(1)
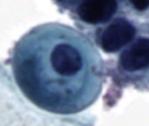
Papanicolaou-stained cervical cytology.
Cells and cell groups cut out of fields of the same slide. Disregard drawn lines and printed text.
Finding: squamous metaplasia
Category: non-neoplastic finding
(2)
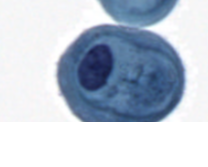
Finding: atypical squamous cells, cannot exclude HSIL (ASC-H)
Category: epithelial cell abnormality, squamous